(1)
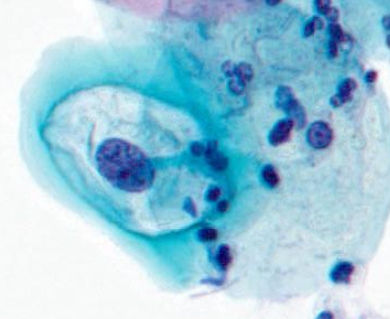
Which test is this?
Cervical cytology, Papanicolaou stain.
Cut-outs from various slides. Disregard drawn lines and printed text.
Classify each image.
Read as low-grade squamous intraepithelial lesion (LSIL).
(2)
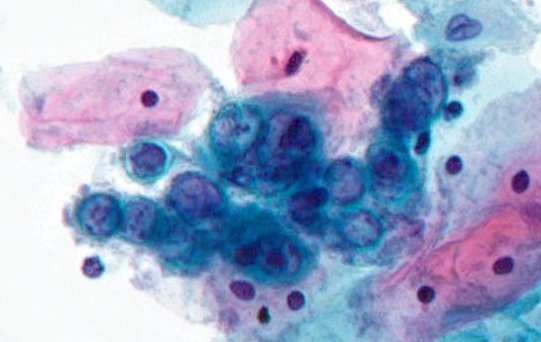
HSV-infected cell(s).
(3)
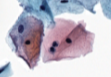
The finding here is superficial squamous cell(s).
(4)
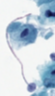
This shows fungal organisms morphologically consistent with Candida spp.
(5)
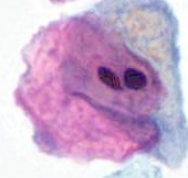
Superficial squamous cell(s). Category: normal cellular component.